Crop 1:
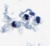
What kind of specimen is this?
Cervical cytology, Papanicolaou stain.
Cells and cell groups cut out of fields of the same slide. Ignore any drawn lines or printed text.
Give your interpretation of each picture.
This shows polymorphonuclear neutrophil(s).
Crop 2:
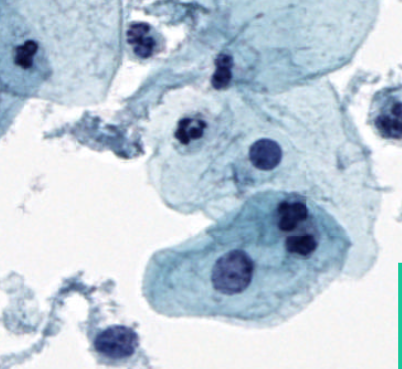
Interpretation: intermediate squamous cell(s).
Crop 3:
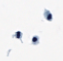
Read as polymorphonuclear neutrophil(s).
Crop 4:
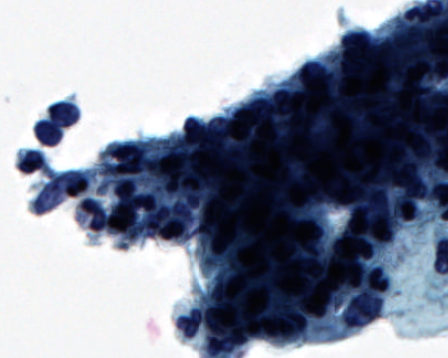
Polymorphonuclear neutrophil(s).
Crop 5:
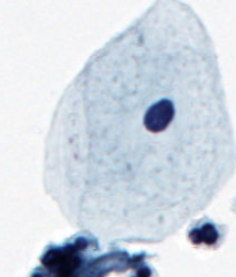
Read as superficial squamous cell(s).